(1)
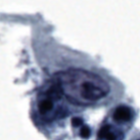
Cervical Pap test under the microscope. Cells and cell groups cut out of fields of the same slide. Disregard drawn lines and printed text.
Seen here: HSIL (category: epithelial cell abnormality, squamous).
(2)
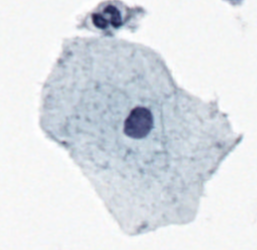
The finding here is intermediate squamous cell(s).
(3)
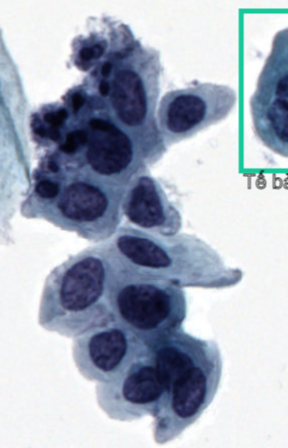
ASC-H.
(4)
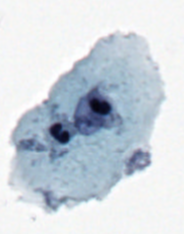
Seen here: intermediate squamous cell(s) (category: normal cellular component).
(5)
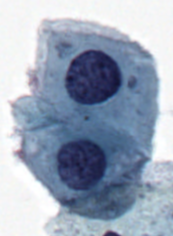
Read as ASC-H.
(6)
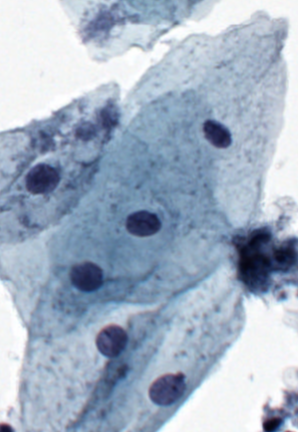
The finding here is intermediate squamous cell(s).